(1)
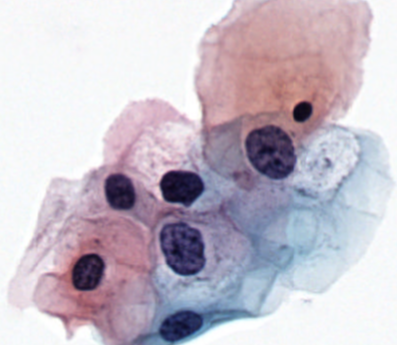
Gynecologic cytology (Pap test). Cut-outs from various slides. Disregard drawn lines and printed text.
Seen here: LSIL (category: epithelial cell abnormality, squamous).
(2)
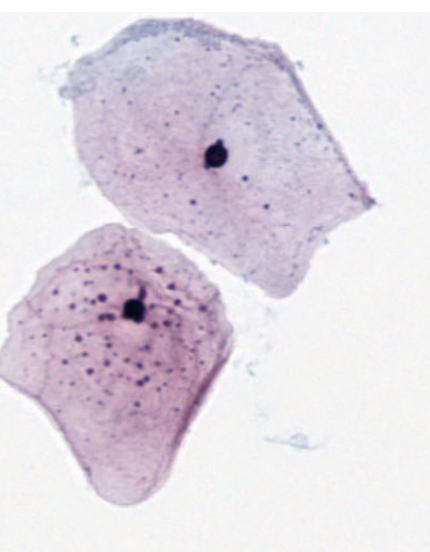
Interpretation: superficial squamous cell(s).
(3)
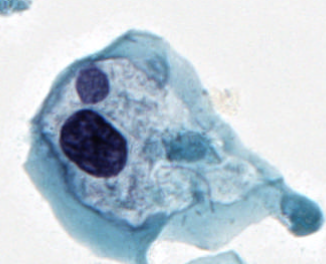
The finding here is LSIL.
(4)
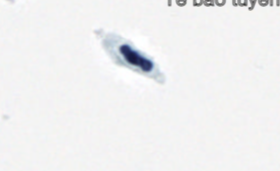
Endocervical cell(s). Category: normal cellular component.
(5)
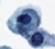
LSIL.